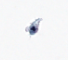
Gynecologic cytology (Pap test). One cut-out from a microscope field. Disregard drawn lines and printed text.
Read as neutrophil(s).